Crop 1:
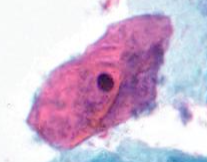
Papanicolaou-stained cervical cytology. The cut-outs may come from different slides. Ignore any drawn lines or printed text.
Interpretation: Gardnerella vaginalis (shift in flora suggestive of bacterial vaginosis).
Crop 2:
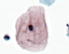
Superficial squamous cell(s). Category: normal cellular component.
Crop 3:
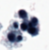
Read as histiocyte(s).
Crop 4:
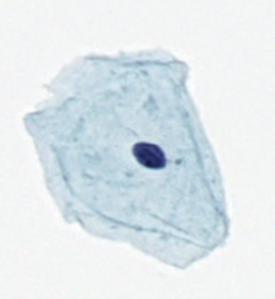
Interpretation: intermediate squamous cell(s).
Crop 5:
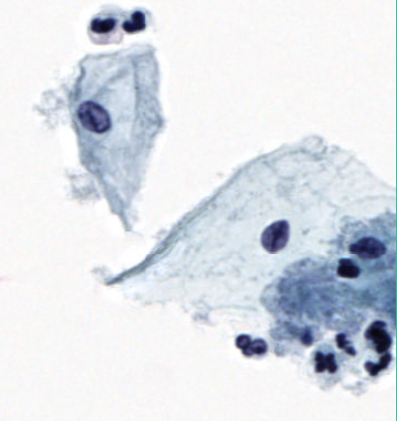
The finding here is intermediate squamous cell(s).